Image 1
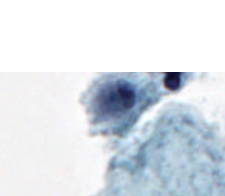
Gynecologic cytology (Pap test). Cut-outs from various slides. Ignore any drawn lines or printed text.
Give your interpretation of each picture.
The finding here is Trichomonas vaginalis.
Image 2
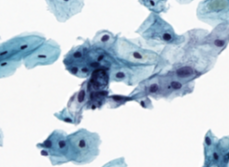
ASC-US. Category: epithelial cell abnormality, squamous.
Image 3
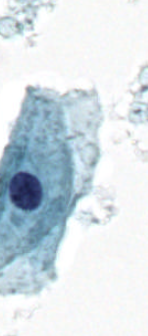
Intermediate squamous cell(s).
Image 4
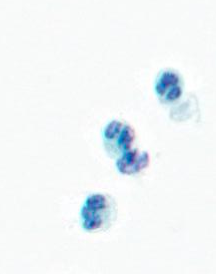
This shows polymorphonuclear neutrophil(s).
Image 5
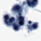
Interpretation: polymorphonuclear neutrophil(s).
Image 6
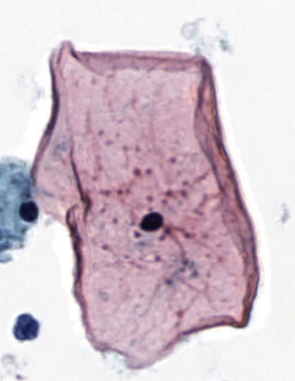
Seen here: superficial squamous cell(s) (category: normal cellular component).
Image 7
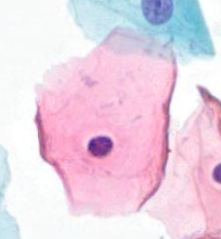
The finding here is superficial squamous cell(s).
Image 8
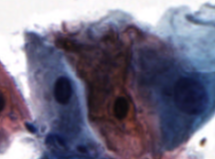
This shows superficial squamous cell(s).